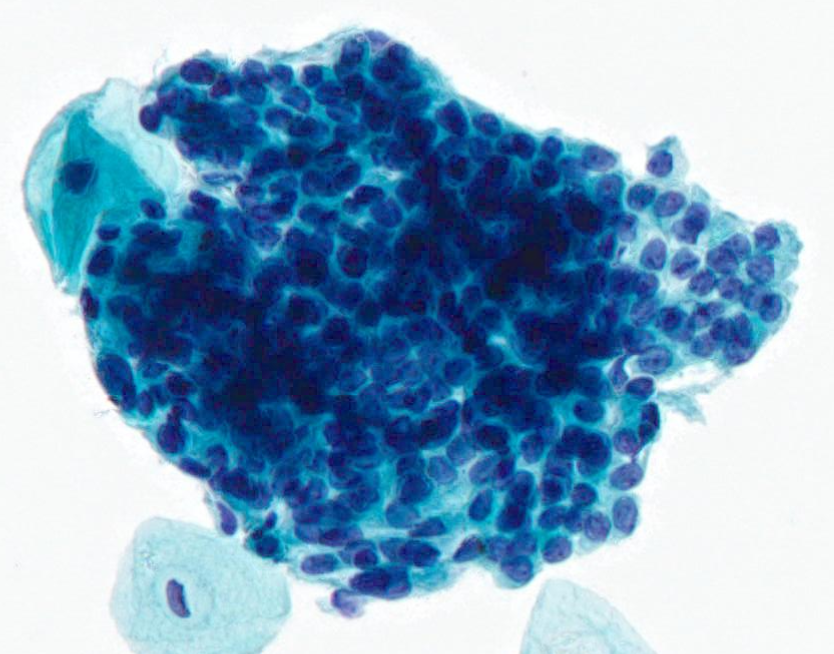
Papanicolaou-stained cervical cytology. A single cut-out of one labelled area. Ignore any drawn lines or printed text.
Finding: endocervical glandular cell(s)
Category: normal cellular component